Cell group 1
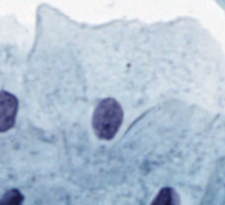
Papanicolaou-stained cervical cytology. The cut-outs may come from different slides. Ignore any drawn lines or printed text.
Read as intermediate squamous cell(s).
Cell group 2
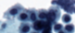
This shows high-grade squamous intraepithelial lesion (HSIL).
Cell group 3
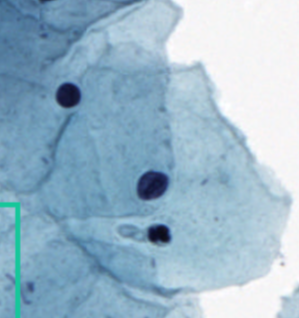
Interpretation: superficial squamous cell(s).
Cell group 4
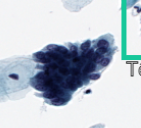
This shows endocervical cell(s).
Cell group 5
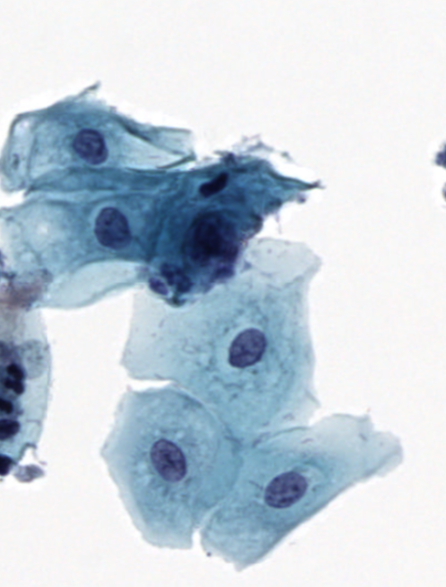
Intermediate squamous cell(s). Category: normal cellular component.